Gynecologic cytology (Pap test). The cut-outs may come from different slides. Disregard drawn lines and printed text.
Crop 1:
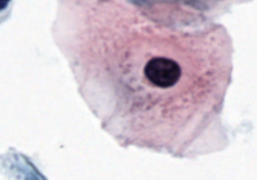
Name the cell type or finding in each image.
The finding here is intermediate squamous cell(s).
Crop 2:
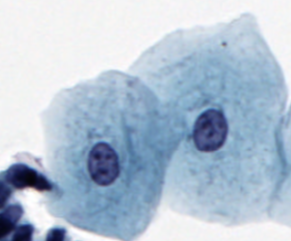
Read as intermediate squamous cell(s).
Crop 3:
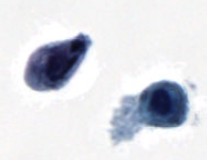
Basal cell(s).
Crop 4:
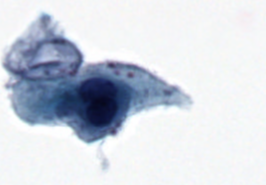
Read as squamous metaplasia.
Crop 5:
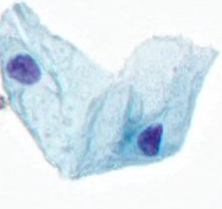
Interpretation: intermediate squamous cell(s).